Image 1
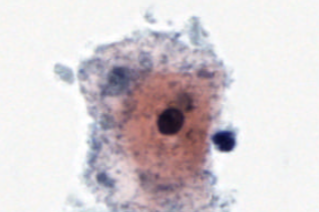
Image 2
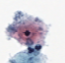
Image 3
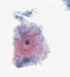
Gynecologic cytology (Pap test).
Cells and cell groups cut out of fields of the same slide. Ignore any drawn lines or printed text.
Image 1: shift in flora suggestive of bacterial vaginosis
Image 2: shift in flora suggestive of bacterial vaginosis
Image 3: shift in flora suggestive of bacterial vaginosis